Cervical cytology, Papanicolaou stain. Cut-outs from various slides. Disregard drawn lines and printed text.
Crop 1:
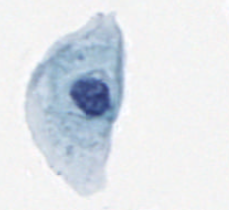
This shows intermediate squamous cell(s).
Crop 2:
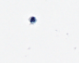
Interpretation: polymorphonuclear neutrophil(s).
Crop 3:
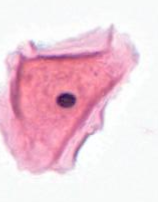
Interpretation: superficial squamous cell(s).
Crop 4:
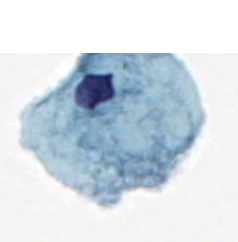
Read as intermediate squamous cell(s).
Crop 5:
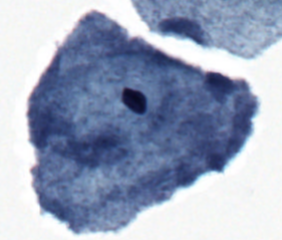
This shows Gardnerella vaginalis.